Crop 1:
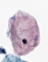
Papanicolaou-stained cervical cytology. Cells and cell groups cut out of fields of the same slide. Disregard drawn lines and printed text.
The finding here is superficial squamous cell(s).
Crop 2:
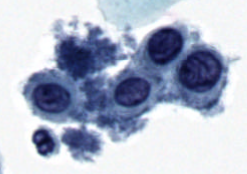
Seen here: high-grade squamous intraepithelial lesion (HSIL) (category: epithelial cell abnormality, squamous).
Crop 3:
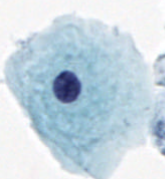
The finding here is intermediate squamous cell(s).
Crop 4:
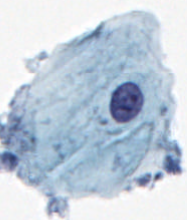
This shows intermediate squamous cell(s).